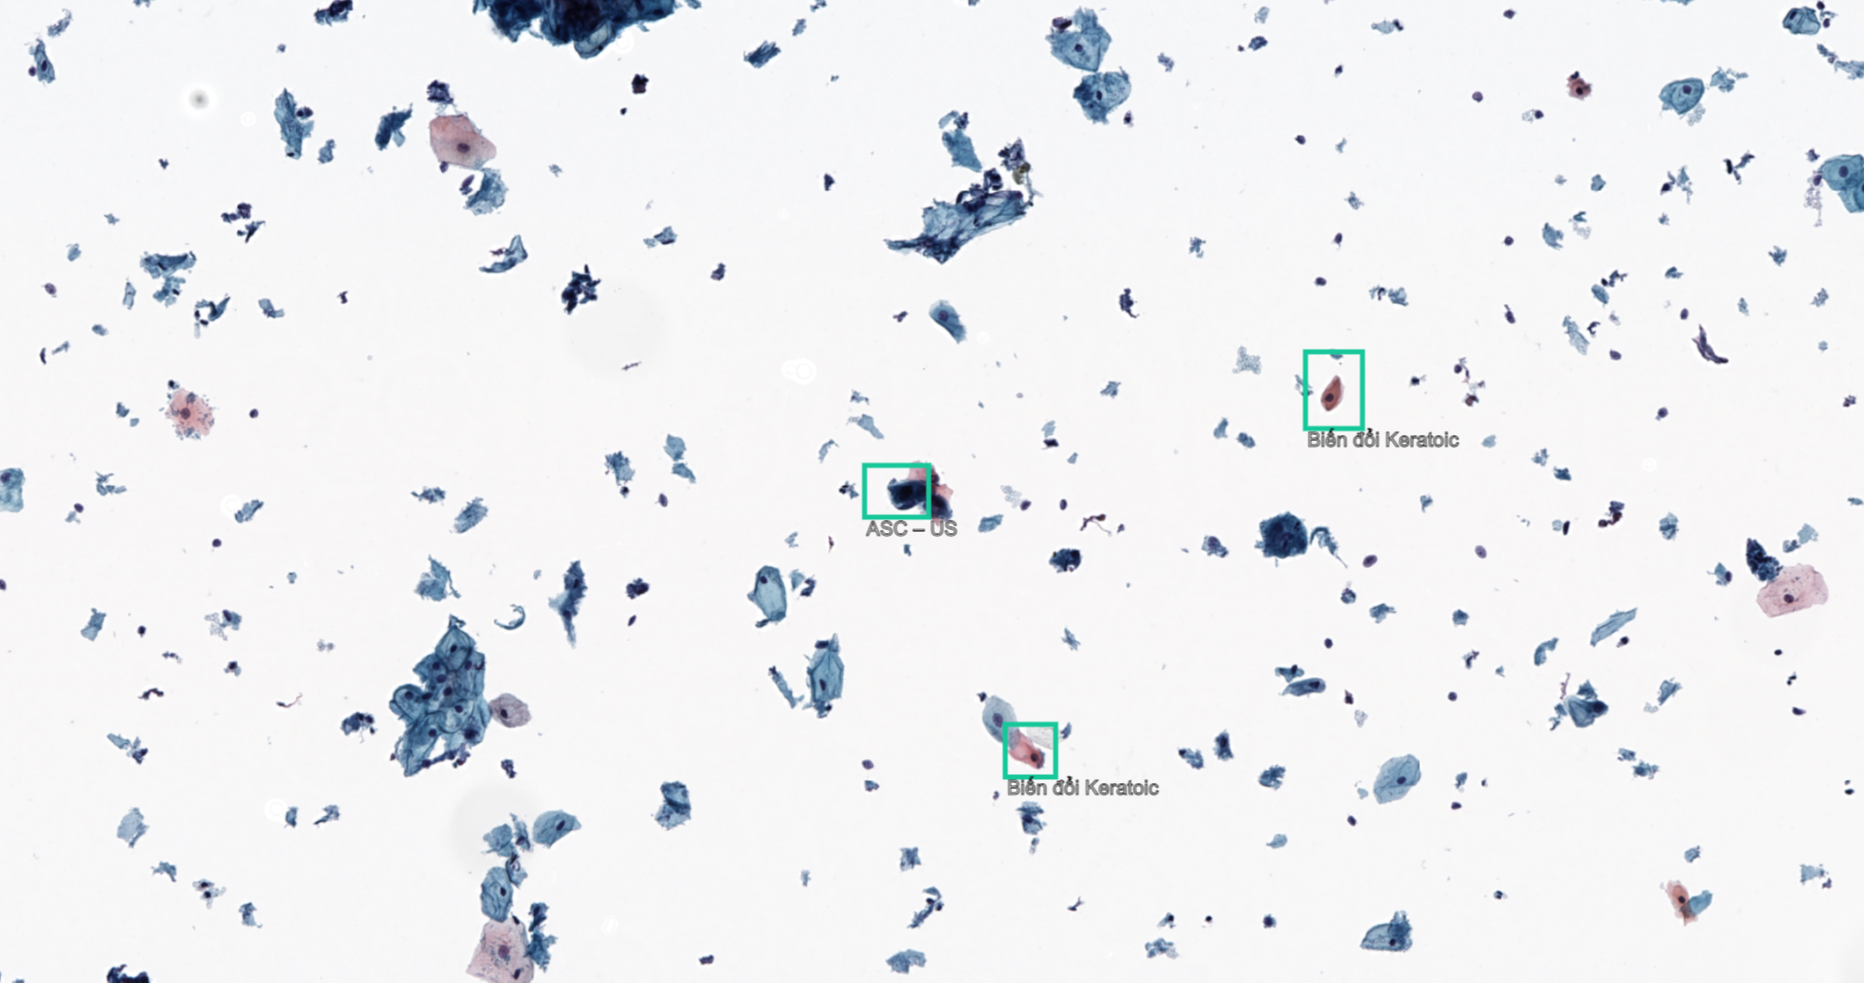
Gynecologic cytology (Pap test).
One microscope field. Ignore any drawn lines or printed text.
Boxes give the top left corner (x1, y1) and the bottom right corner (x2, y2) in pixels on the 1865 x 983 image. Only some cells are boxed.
Superficial squamous cell(s) at x1=360, y1=626, x2=557, y2=777
Squamous metaplasia at x1=923, y1=288, x2=984, y2=356
Keratotic change at x1=1006, y1=725, x2=1056, y2=777
Squamous metaplasia at x1=1265, y1=660, x2=1350, y2=706
Keratotic change at x1=1306, y1=352, x2=1363, y2=429